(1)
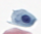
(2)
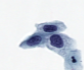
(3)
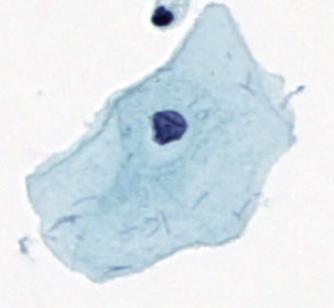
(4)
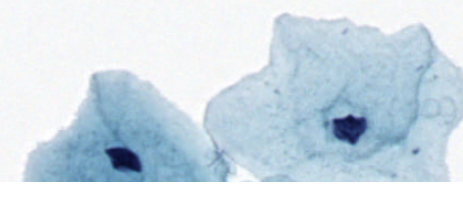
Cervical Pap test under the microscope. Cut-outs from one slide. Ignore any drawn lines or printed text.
Image 1: squamous metaplasia
Image 2: atypical squamous cells, cannot exclude HSIL (ASC-H)
Image 3: intermediate squamous cell(s)
Image 4: intermediate squamous cell(s)